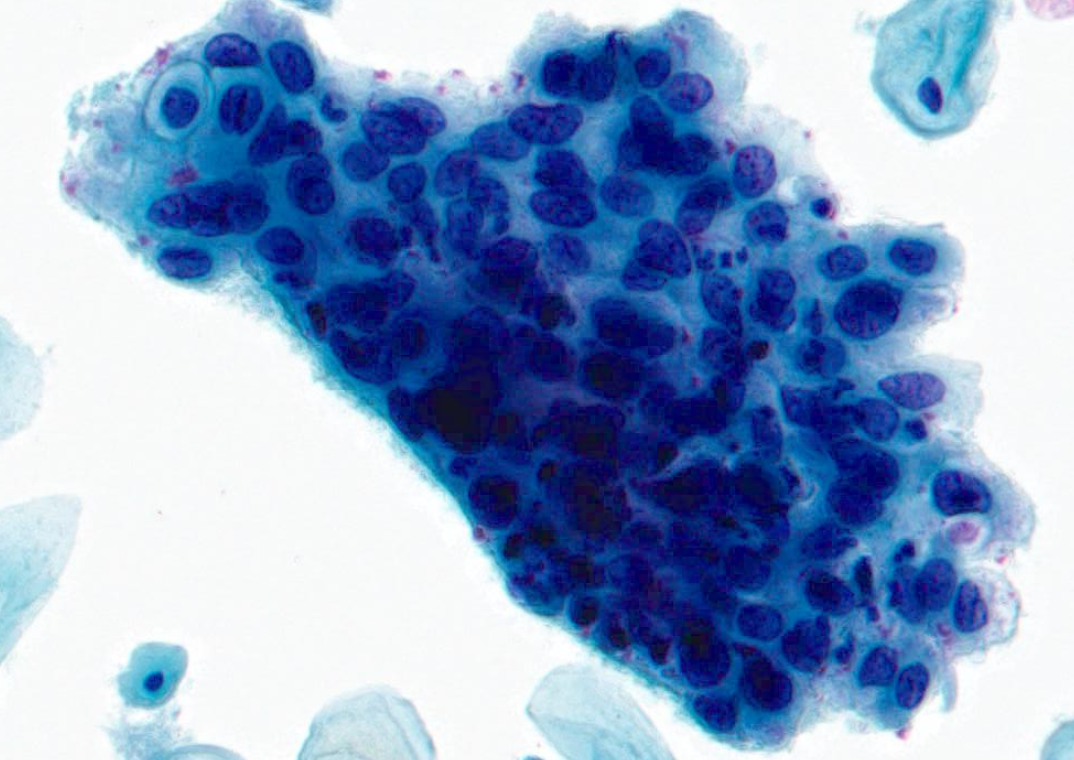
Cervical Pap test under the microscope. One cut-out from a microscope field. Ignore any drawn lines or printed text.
Finding: squamous metaplasia
Category: non-neoplastic finding